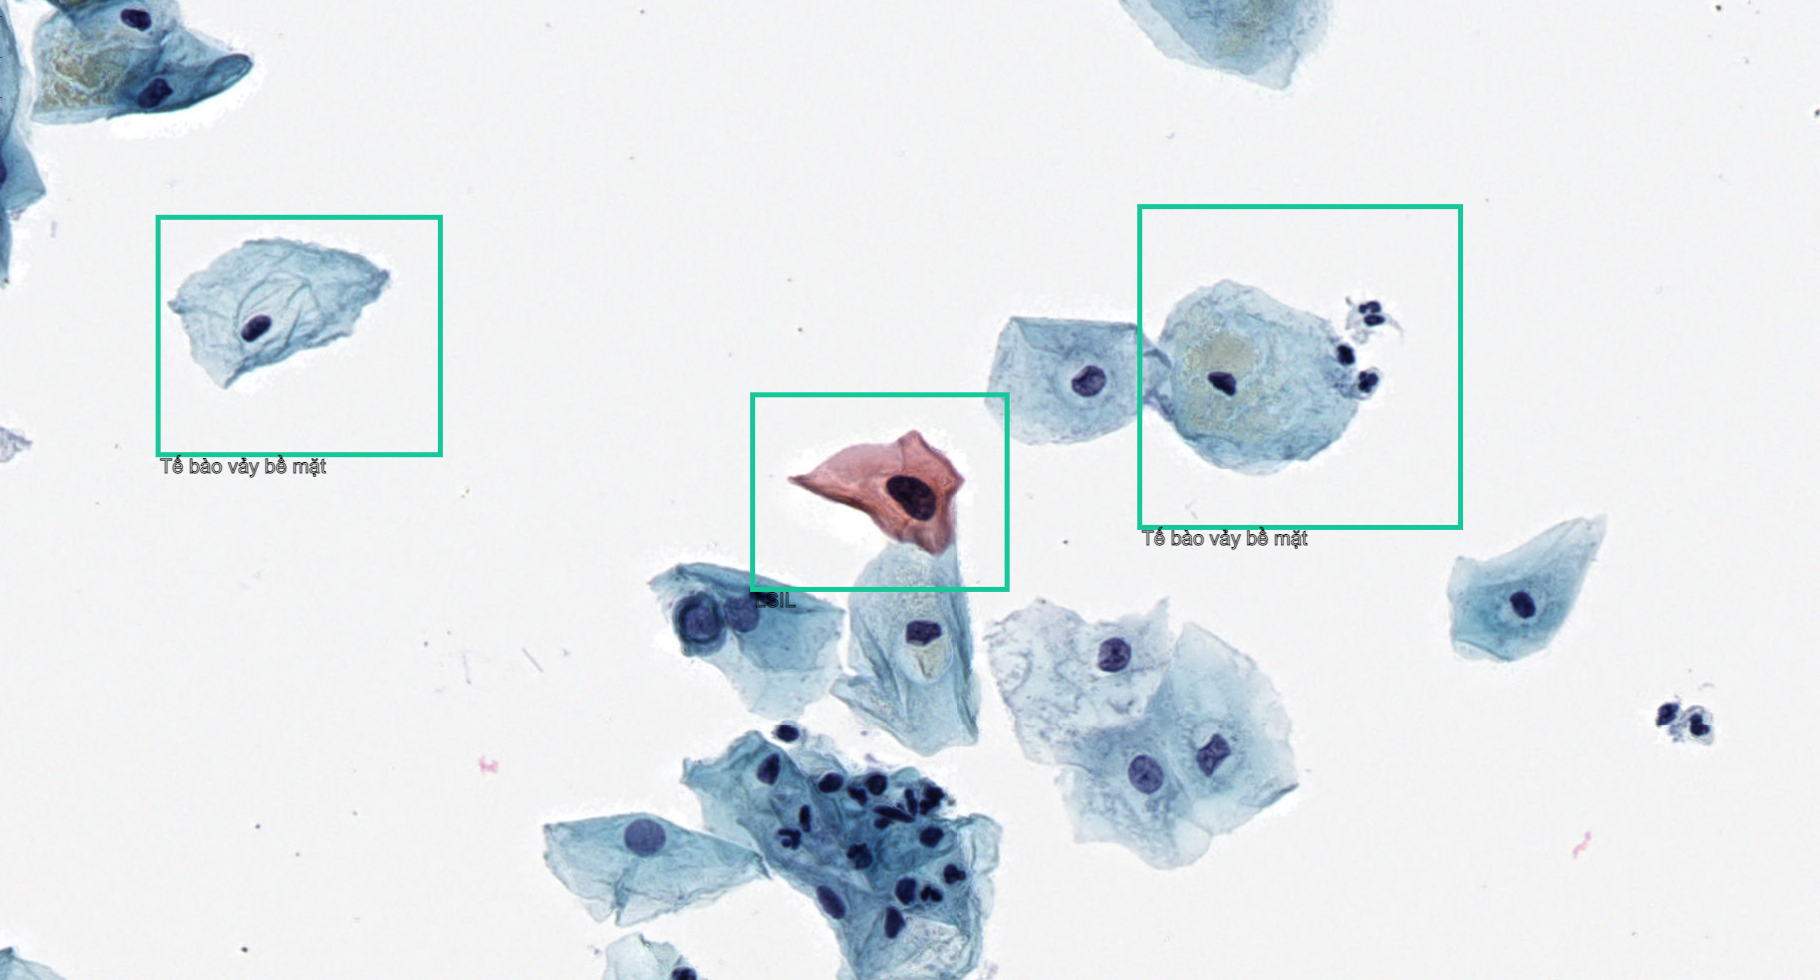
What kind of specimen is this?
Pap test, light microscopy.
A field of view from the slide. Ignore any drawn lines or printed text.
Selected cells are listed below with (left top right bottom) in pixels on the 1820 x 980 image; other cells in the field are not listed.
Superficial squamous cell(s) at (158 217 440 455)
Superficial squamous cell(s) at (1140 207 1461 527)